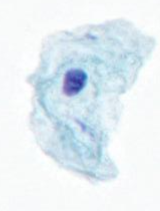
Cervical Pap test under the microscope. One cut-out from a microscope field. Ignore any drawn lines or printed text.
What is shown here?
Intermediate squamous cell(s).